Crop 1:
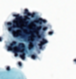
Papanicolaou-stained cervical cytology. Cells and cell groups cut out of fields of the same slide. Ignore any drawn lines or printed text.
Finding: neutrophil(s)
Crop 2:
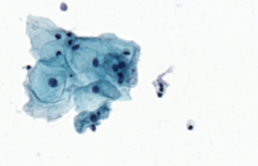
Finding: superficial squamous cell(s)
Category: normal cellular component
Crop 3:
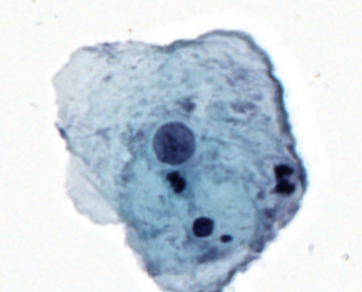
Finding: intermediate squamous cell(s)
Category: normal cellular component
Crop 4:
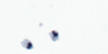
Finding: neutrophil(s)